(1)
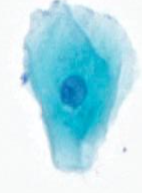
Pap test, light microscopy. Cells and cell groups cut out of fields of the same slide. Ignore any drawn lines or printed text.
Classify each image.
Intermediate squamous cell(s). Category: normal cellular component.
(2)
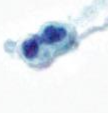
Interpretation: neutrophil(s).
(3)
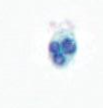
The finding here is neutrophil(s).
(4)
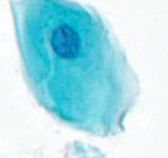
Intermediate squamous cell(s). Category: normal cellular component.